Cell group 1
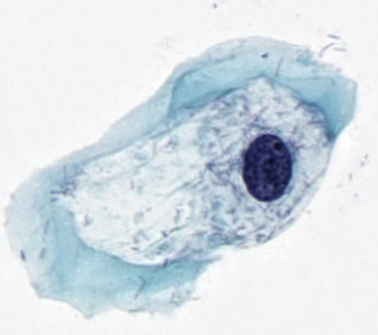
Gynecologic cytology (Pap test).
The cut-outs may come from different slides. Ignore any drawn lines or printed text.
Finding: LSIL
Category: epithelial cell abnormality, squamous
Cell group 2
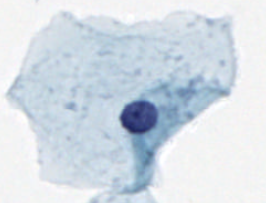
Finding: intermediate squamous cell(s)
Category: normal cellular component
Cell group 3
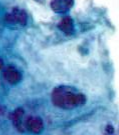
Finding: intermediate squamous cell(s)
Category: normal cellular component
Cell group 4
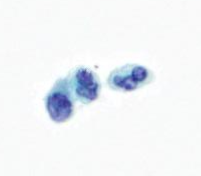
Finding: neutrophil(s)
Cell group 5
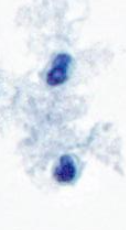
Finding: neutrophil(s)
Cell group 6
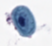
Finding: squamous metaplasia
Category: non-neoplastic finding
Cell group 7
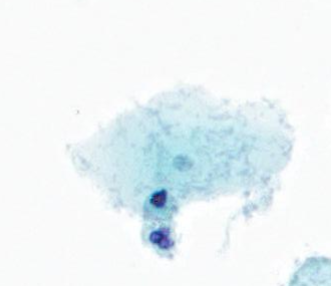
Finding: superficial squamous cell(s)
Category: normal cellular component
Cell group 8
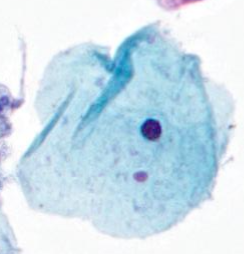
Finding: superficial squamous cell(s)
Category: normal cellular component